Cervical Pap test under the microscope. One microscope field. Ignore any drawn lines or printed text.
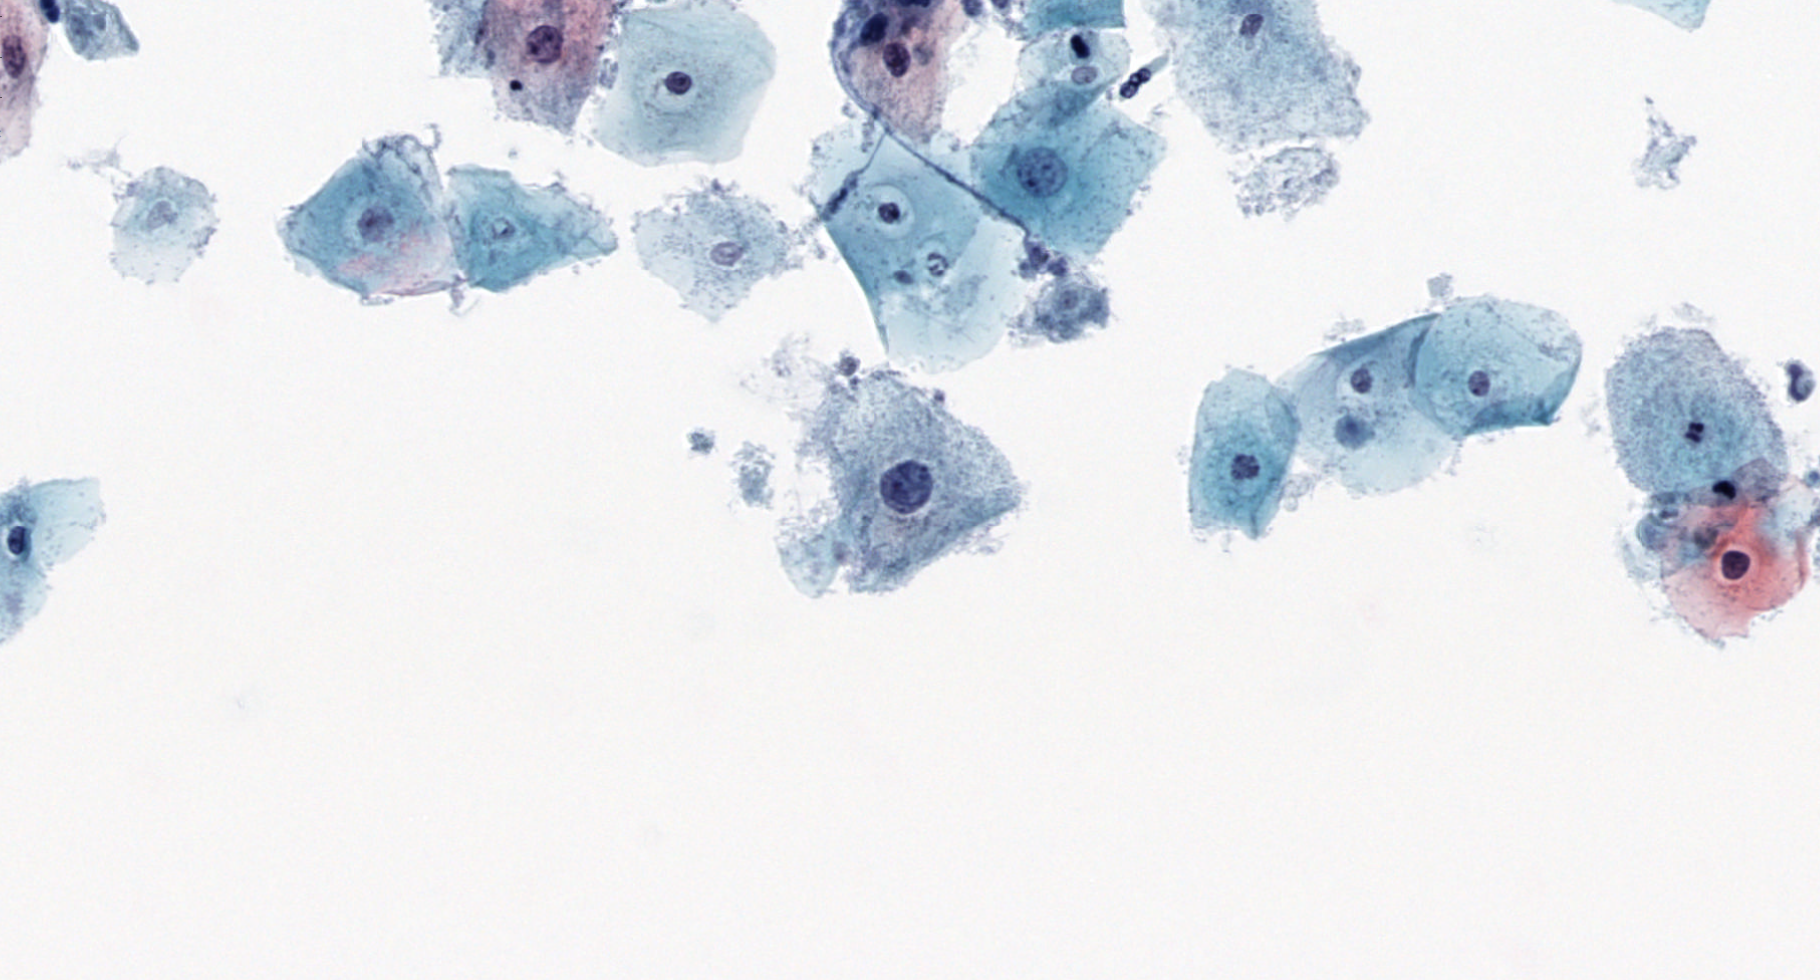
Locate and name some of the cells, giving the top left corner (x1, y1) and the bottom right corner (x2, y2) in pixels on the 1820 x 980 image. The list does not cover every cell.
Trichomonas vaginalis at x1=1288, y1=378, x2=1418, y2=490